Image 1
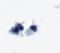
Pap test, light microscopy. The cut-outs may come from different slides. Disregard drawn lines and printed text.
This shows neutrophil(s).
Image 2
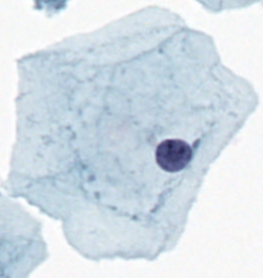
Interpretation: intermediate squamous cell(s).
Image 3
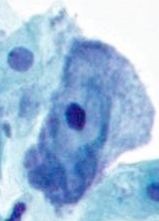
The finding here is Gardnerella vaginalis.
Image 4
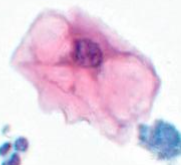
Seen here: intermediate squamous cell(s) (category: normal cellular component).
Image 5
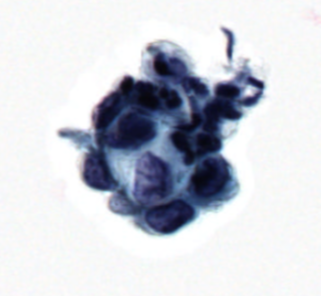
Interpretation: HSIL.
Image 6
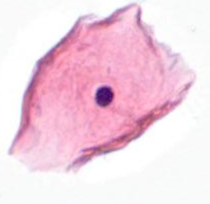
Interpretation: superficial squamous cell(s).